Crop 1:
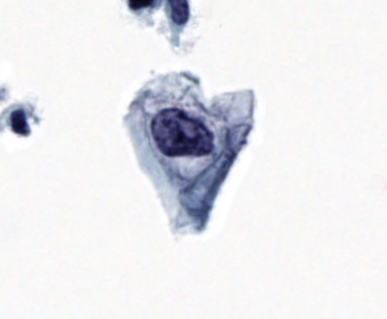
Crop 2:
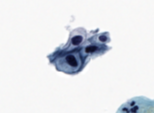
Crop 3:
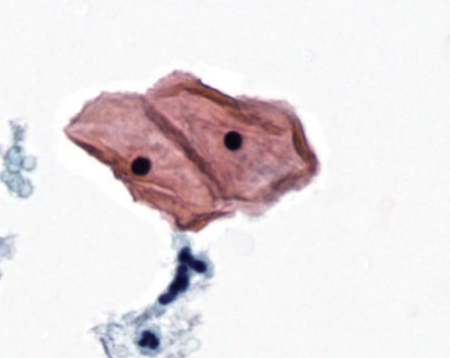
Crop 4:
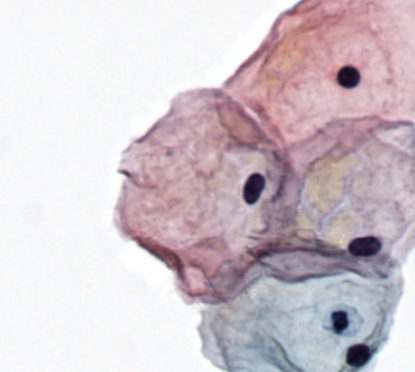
Papanicolaou-stained cervical cytology.
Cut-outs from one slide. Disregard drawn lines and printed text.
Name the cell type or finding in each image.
Crop 1: LSIL
Crop 2: LSIL
Crop 3: superficial squamous cell(s)
Crop 4: superficial squamous cell(s)